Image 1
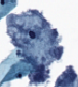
Papanicolaou-stained cervical cytology.
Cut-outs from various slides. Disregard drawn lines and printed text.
Finding: shift in flora suggestive of bacterial vaginosis
Category: organism
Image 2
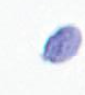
Finding: lymphocyte(s)
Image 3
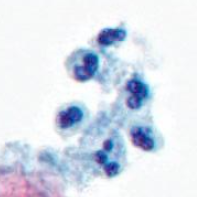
Finding: neutrophil(s)
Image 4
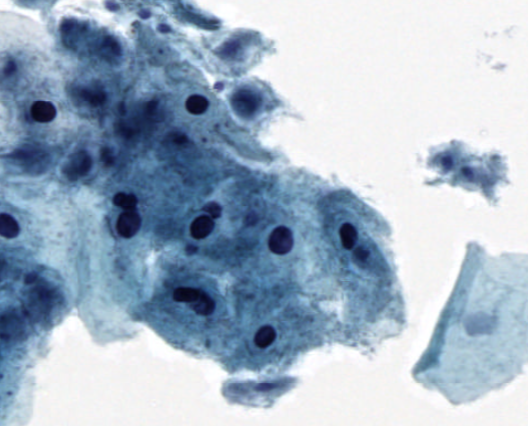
Finding: shift in flora suggestive of bacterial vaginosis
Category: organism